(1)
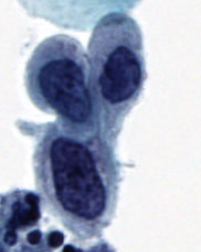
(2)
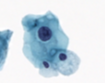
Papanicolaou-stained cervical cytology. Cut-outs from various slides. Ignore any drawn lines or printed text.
{"image_1": "HSIL", "image_2": "LSIL"}